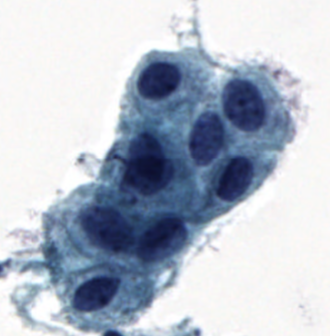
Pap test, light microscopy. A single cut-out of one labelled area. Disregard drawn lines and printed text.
This shows parabasal cell(s).